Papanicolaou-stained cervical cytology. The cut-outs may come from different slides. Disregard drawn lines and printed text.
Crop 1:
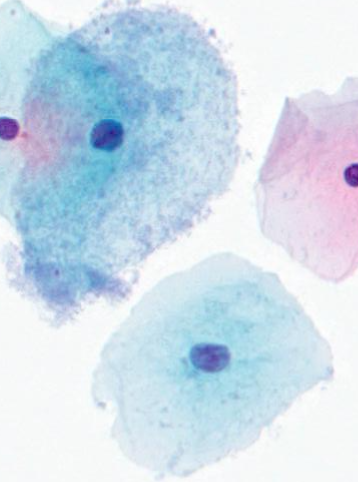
Finding: intermediate squamous cell(s)
Category: normal cellular component
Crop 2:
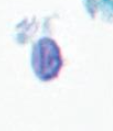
Finding: lymphocyte(s)
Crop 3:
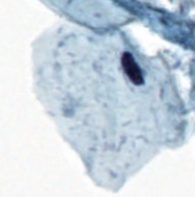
Finding: intermediate squamous cell(s)
Category: normal cellular component
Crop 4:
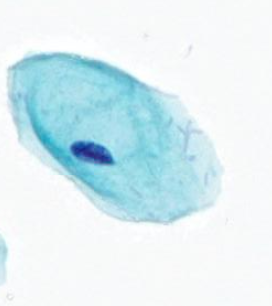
Finding: superficial squamous cell(s)
Category: normal cellular component